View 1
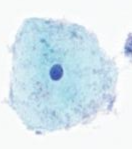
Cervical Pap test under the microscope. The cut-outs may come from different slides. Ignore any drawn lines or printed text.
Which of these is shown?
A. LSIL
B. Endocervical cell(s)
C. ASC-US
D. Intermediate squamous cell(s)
D. Intermediate squamous cell(s)
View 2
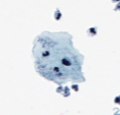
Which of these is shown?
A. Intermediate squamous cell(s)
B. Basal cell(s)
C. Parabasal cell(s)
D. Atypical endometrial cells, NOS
A. Intermediate squamous cell(s)
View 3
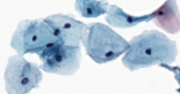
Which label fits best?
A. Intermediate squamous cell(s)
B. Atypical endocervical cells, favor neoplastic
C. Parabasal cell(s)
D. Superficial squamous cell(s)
D. Superficial squamous cell(s)